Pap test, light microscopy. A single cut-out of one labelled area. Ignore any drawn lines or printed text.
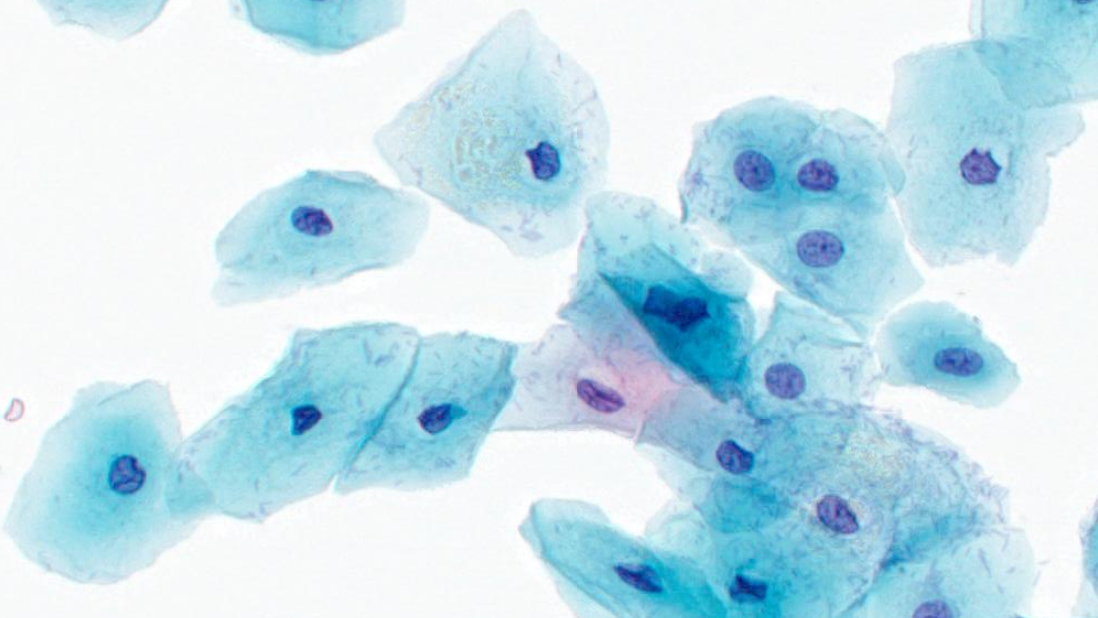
Read as intermediate squamous cell(s).